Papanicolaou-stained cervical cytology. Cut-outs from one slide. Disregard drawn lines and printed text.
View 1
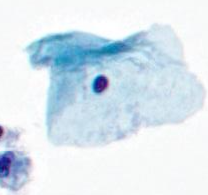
Finding: superficial squamous cell(s)
Category: normal cellular component
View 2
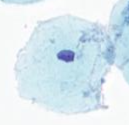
Finding: intermediate squamous cell(s)
Category: normal cellular component
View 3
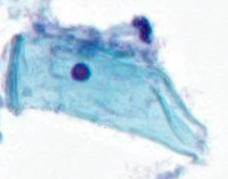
Finding: superficial squamous cell(s)
Category: normal cellular component
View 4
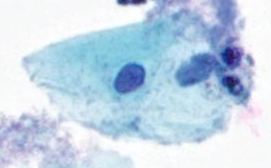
Finding: intermediate squamous cell(s)
Category: normal cellular component
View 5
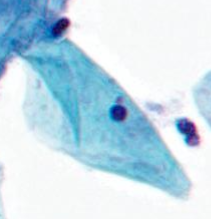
Finding: superficial squamous cell(s)
Category: normal cellular component
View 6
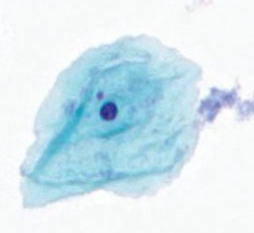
Finding: superficial squamous cell(s)
Category: normal cellular component
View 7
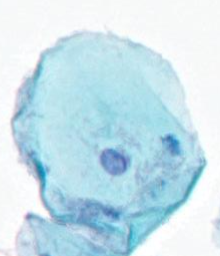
Finding: intermediate squamous cell(s)
Category: normal cellular component
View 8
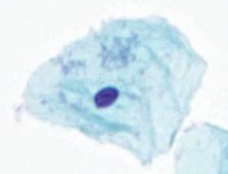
Finding: intermediate squamous cell(s)
Category: normal cellular component